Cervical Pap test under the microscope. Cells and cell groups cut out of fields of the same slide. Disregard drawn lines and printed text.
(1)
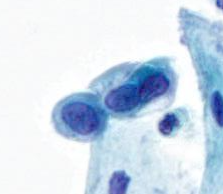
Finding: ASC-H
Category: epithelial cell abnormality, squamous
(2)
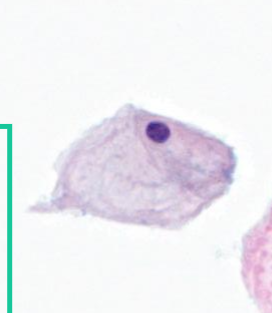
Finding: superficial squamous cell(s)
Category: normal cellular component
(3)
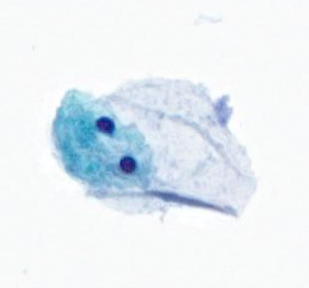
Finding: superficial squamous cell(s)
Category: normal cellular component
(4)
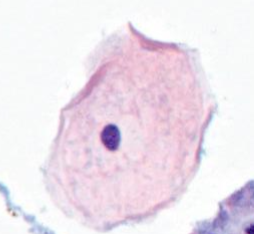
Finding: superficial squamous cell(s)
Category: normal cellular component
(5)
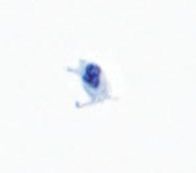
Finding: neutrophil(s)